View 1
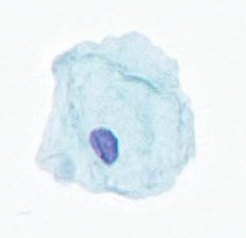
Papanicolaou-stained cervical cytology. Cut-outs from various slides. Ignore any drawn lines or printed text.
Finding: intermediate squamous cell(s)
Category: normal cellular component
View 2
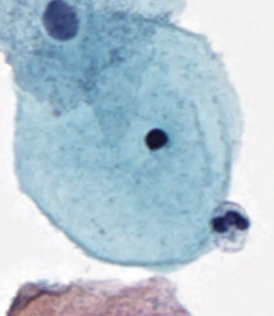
Finding: superficial squamous cell(s)
Category: normal cellular component
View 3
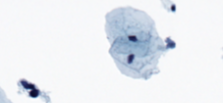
Finding: superficial squamous cell(s)
Category: normal cellular component
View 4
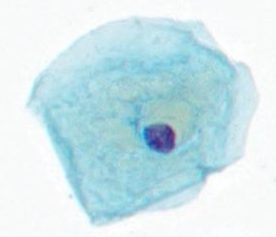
Finding: intermediate squamous cell(s)
Category: normal cellular component